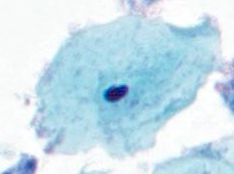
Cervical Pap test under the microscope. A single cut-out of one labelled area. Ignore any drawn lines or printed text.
{"finding": "superficial squamous cell(s)", "category": "normal cellular component"}